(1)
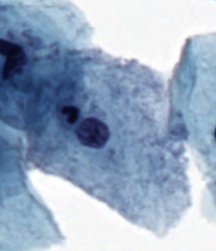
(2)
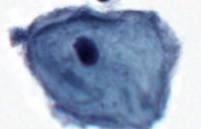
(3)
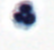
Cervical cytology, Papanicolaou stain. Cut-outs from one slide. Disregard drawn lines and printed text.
Image 1: Gardnerella vaginalis (shift in flora suggestive of bacterial vaginosis)
Image 2: superficial squamous cell(s)
Image 3: polymorphonuclear neutrophil(s)